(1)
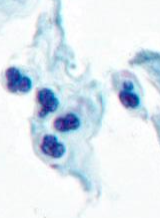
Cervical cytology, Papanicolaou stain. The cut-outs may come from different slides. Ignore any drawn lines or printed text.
The finding here is neutrophil(s).
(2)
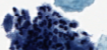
Read as neutrophil(s).